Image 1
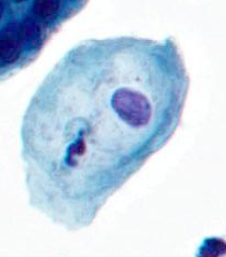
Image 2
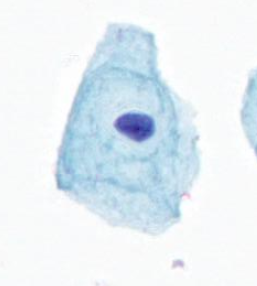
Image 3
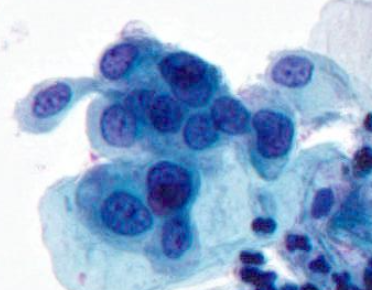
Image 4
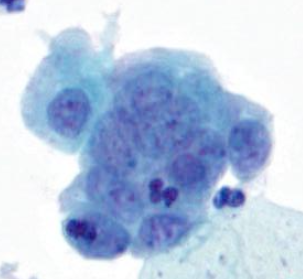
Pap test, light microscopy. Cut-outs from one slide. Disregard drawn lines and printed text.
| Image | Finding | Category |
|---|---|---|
| 1 | intermediate squamous cell(s) | normal cellular component |
| 2 | intermediate squamous cell(s) | normal cellular component |
| 3 | atypical squamous cells, cannot exclude HSIL (ASC-H) | epithelial cell abnormality, squamous |
| 4 | HSV-infected cell(s) | organism |